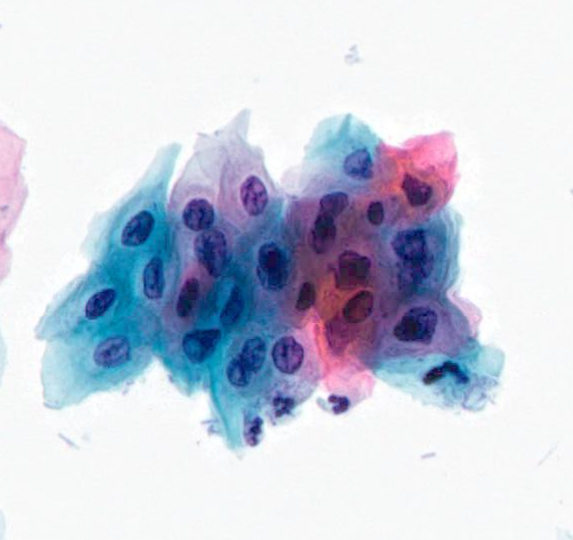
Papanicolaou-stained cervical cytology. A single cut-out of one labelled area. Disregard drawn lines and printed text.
Read as low-grade squamous intraepithelial lesion (LSIL).